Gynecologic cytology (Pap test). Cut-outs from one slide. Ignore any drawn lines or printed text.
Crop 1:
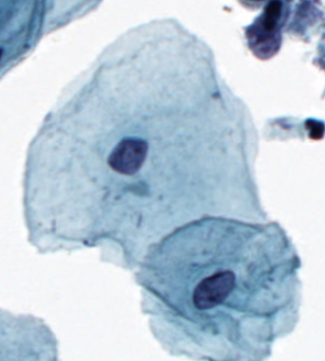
This shows intermediate squamous cell(s).
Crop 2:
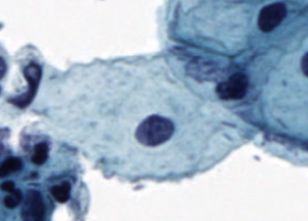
Interpretation: intermediate squamous cell(s).
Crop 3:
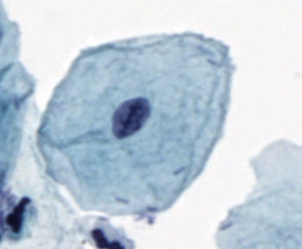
Seen here: intermediate squamous cell(s) (category: normal cellular component).
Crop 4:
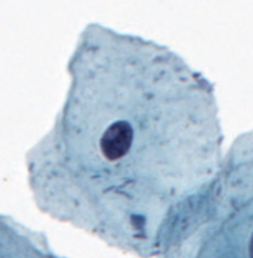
Intermediate squamous cell(s).
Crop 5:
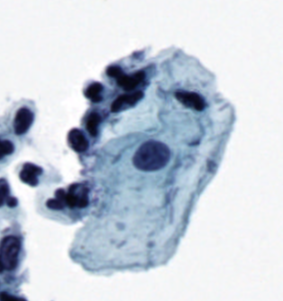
The finding here is intermediate squamous cell(s).